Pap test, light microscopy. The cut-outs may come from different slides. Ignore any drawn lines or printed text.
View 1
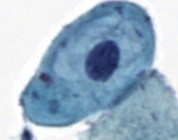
Interpretation: parabasal cell(s).
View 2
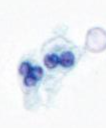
Read as neutrophil(s).
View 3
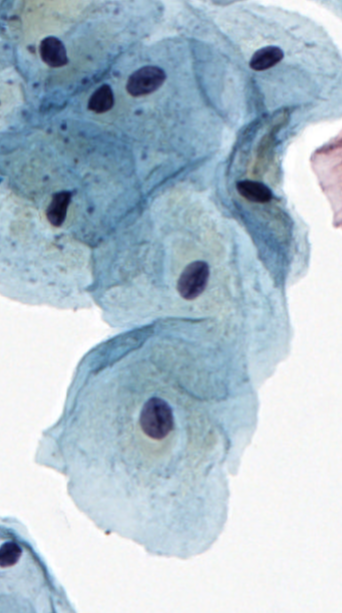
This shows intermediate squamous cell(s).
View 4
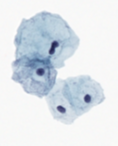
Interpretation: superficial squamous cell(s).
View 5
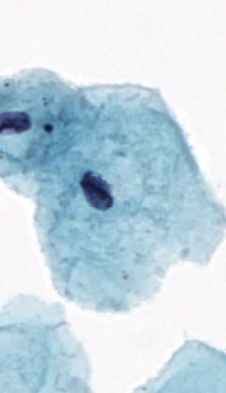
Interpretation: intermediate squamous cell(s).
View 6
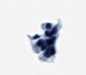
Interpretation: endocervical cell(s).
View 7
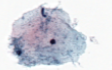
Gardnerella vaginalis. Category: organism.
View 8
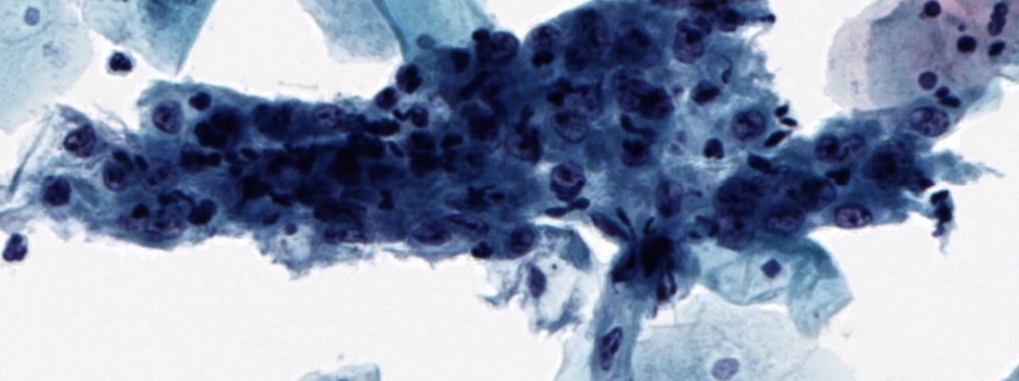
Interpretation: squamous cell(s) with repair.